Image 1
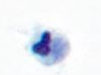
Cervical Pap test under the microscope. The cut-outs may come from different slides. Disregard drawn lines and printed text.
Interpretation: neutrophil(s).
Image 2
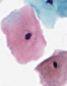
Superficial squamous cell(s).
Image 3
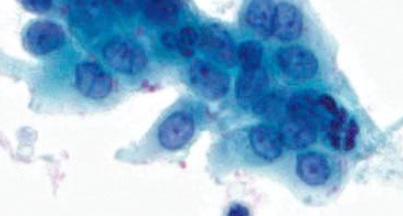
Endocervical glandular cell(s).
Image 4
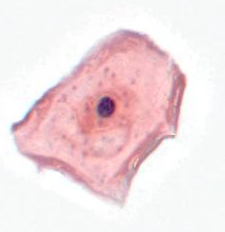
Seen here: superficial squamous cell(s) (category: normal cellular component).